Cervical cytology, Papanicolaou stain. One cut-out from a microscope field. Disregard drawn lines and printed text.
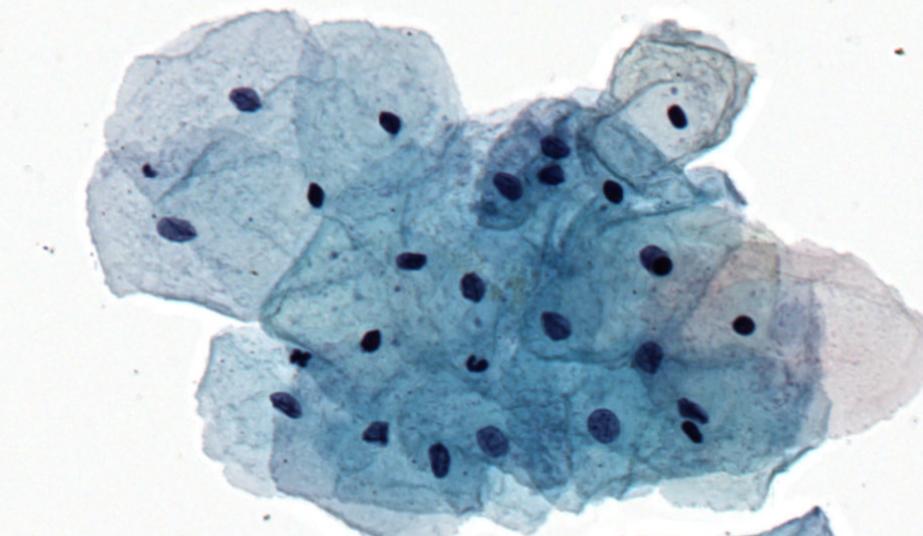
Finding: intermediate squamous cell(s)
Category: normal cellular component